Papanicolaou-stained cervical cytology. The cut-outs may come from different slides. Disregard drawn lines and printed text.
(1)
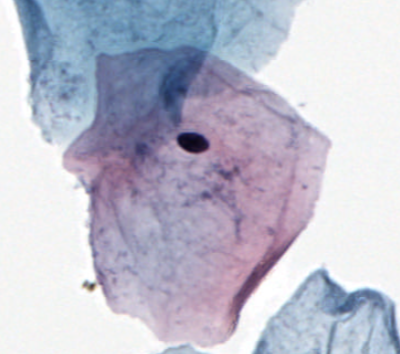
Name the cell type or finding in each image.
Superficial squamous cell(s).
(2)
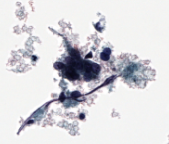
This shows high-grade squamous intraepithelial lesion (HSIL).
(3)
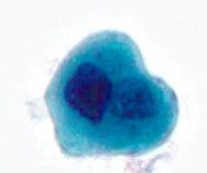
Interpretation: atypical squamous cells, cannot exclude HSIL (ASC-H).
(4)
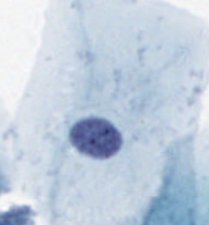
This shows intermediate squamous cell(s).
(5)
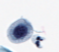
Read as atypical squamous cells, cannot exclude HSIL (ASC-H).